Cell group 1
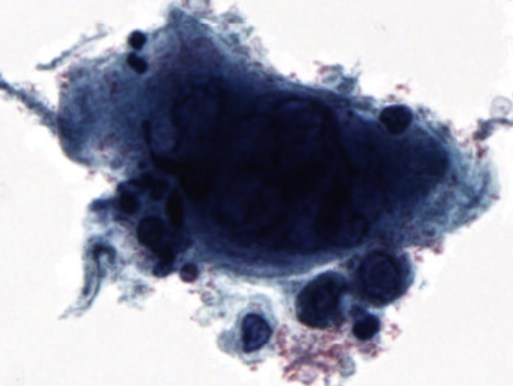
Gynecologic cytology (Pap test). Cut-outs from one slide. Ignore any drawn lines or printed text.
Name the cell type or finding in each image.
Read as cellular changes consistent with herpes simplex virus.
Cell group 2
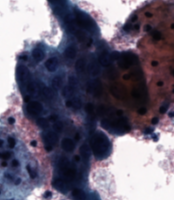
Read as cellular changes consistent with herpes simplex virus.
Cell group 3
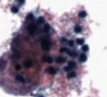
Read as Gardnerella vaginalis (shift in flora suggestive of bacterial vaginosis).